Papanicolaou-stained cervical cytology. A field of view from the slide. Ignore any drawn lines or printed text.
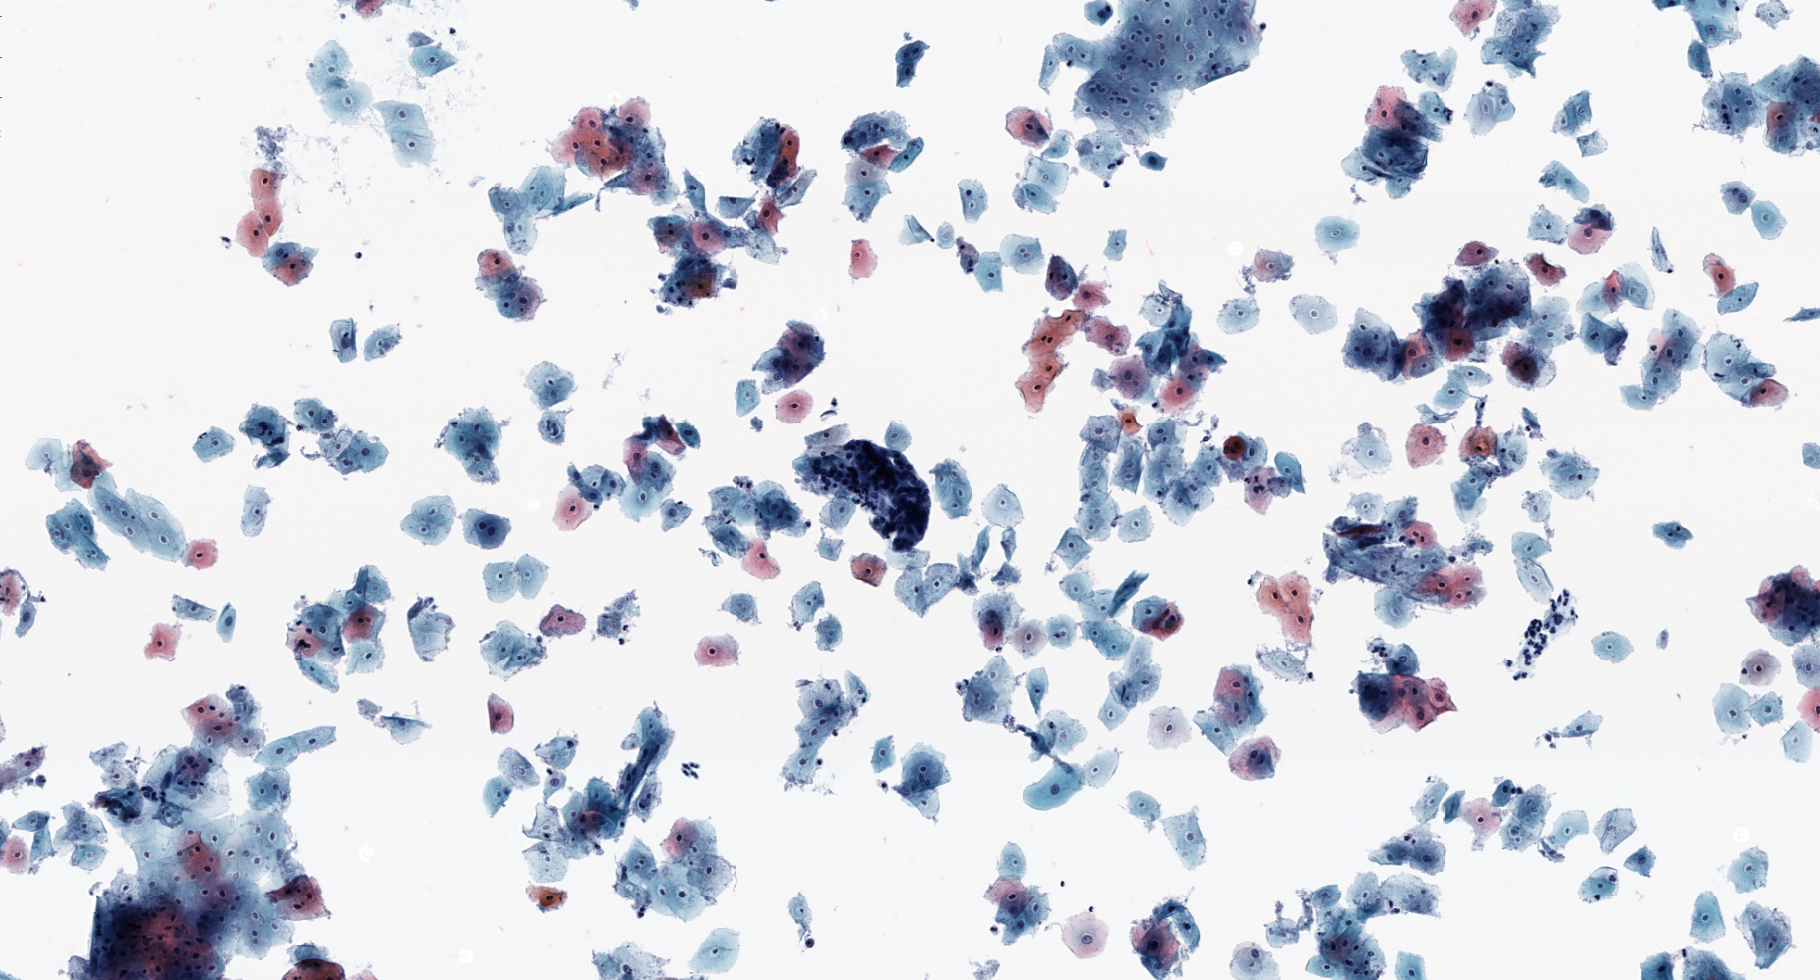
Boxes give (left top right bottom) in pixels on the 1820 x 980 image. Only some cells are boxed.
Squamous cell(s) with a perinuclear halo at (657 607 772 700)
Squamous cell(s) with a perinuclear halo at (954 468 1055 546)
Squamous cell(s) with a perinuclear halo at (1032 0 1280 186)
Squamous cell(s) with a perinuclear halo at (1131 783 1245 892)